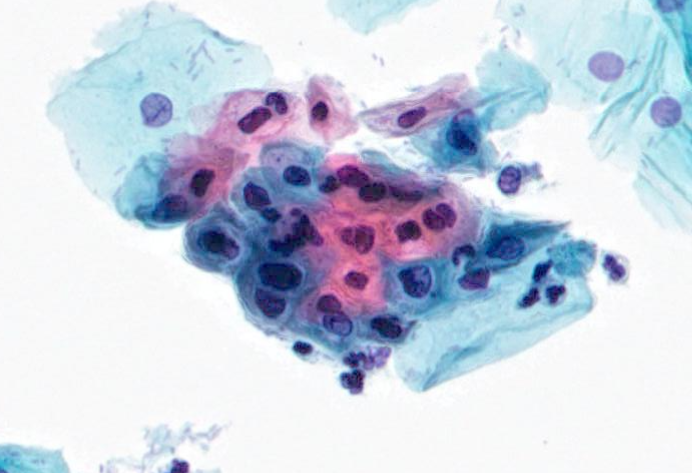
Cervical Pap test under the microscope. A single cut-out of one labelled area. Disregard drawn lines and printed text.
The finding here is low-grade squamous intraepithelial lesion (LSIL).